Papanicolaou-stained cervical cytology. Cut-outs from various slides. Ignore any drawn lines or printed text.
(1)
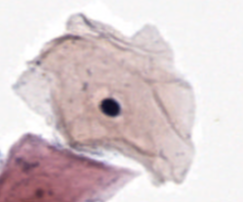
Superficial squamous cell(s). Category: normal cellular component.
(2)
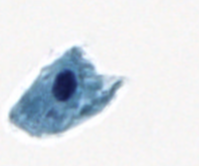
Interpretation: intermediate squamous cell(s).